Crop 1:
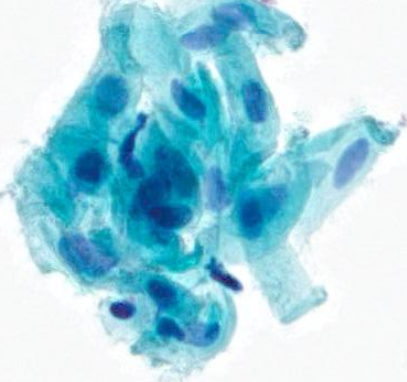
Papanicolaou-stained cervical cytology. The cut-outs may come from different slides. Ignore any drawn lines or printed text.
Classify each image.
This shows squamous metaplasia.
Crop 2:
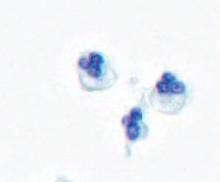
Interpretation: neutrophil(s).
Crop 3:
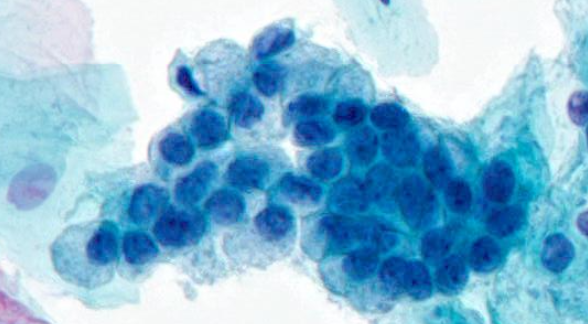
Endocervical cell(s). Category: normal cellular component.
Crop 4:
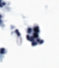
Neutrophil(s).
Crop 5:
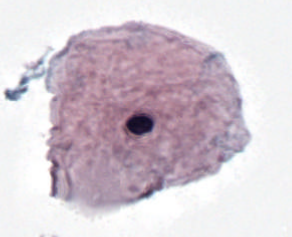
This shows superficial squamous cell(s).